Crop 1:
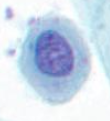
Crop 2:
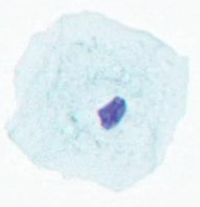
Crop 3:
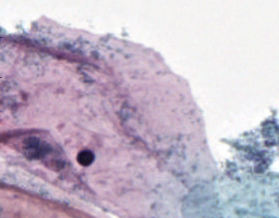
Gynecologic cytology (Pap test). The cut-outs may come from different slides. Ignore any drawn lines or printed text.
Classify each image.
Crop 1: squamous metaplasia
Crop 2: superficial squamous cell(s)
Crop 3: superficial squamous cell(s)